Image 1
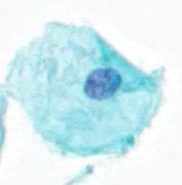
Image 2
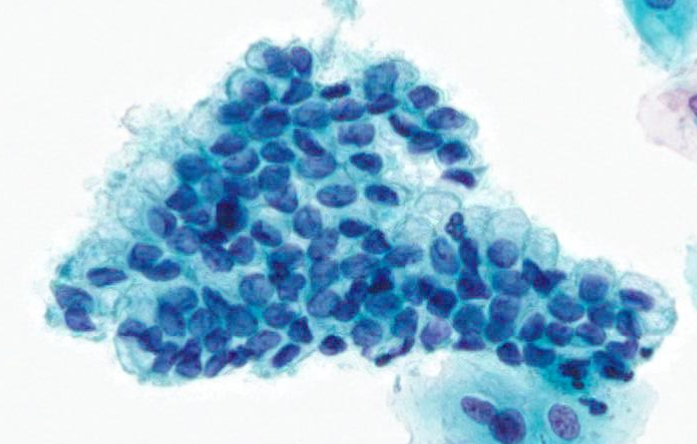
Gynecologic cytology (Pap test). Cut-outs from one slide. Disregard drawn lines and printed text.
Image 1: intermediate squamous cell(s)
Image 2: endocervical glandular cell(s)